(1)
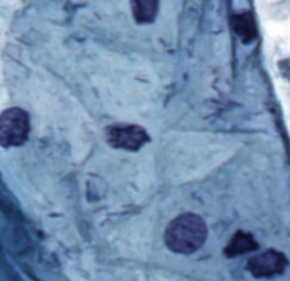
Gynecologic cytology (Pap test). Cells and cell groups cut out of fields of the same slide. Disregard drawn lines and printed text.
{"finding": "intermediate squamous cell(s)", "category": "normal cellular component"}
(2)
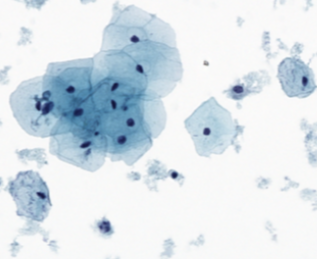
{"finding": "superficial squamous cell(s)", "category": "normal cellular component"}
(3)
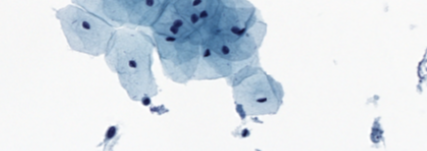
{"finding": "superficial squamous cell(s)", "category": "normal cellular component"}
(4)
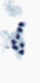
{"finding": "neutrophil(s)"}
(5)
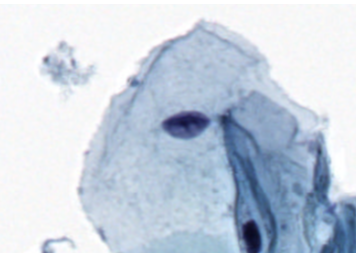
{"finding": "intermediate squamous cell(s)", "category": "normal cellular component"}
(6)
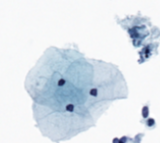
{"finding": "superficial squamous cell(s)", "category": "normal cellular component"}
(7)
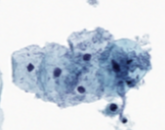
{"finding": "Gardnerella vaginalis", "category": "organism"}
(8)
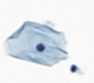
{"finding": "superficial squamous cell(s)", "category": "normal cellular component"}